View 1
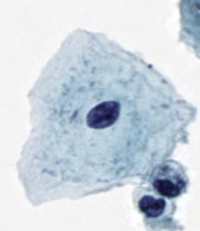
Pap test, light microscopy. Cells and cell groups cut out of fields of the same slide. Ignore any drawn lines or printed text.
{"finding": "intermediate squamous cell(s)", "category": "normal cellular component"}
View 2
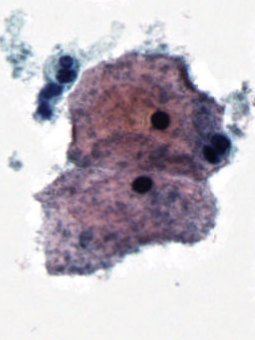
{"finding": "superficial squamous cell(s)", "category": "normal cellular component"}
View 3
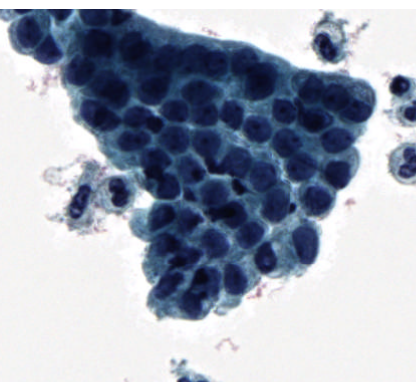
{"finding": "endocervical cell(s)", "category": "normal cellular component"}
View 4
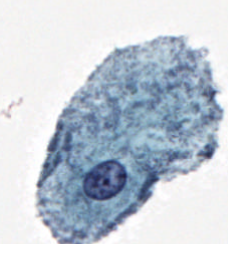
{"finding": "intermediate squamous cell(s)", "category": "normal cellular component"}